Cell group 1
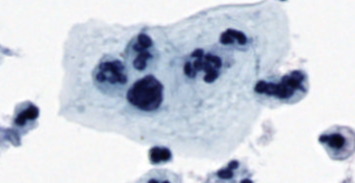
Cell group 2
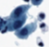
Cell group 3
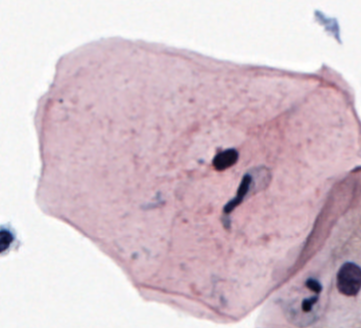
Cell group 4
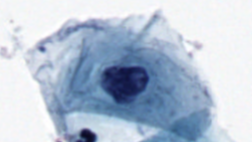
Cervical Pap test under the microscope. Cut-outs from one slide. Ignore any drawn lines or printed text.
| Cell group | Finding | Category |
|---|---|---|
| 1 | intermediate squamous cell(s) | normal cellular component |
| 2 | endocervical cell(s) | normal cellular component |
| 3 | superficial squamous cell(s) | normal cellular component |
| 4 | intermediate squamous cell(s) | normal cellular component |